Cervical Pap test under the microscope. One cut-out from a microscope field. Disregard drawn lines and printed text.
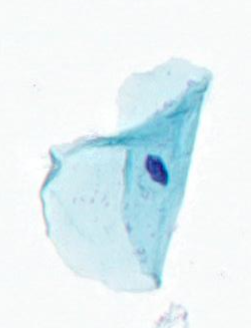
{"finding": "superficial squamous cell(s)", "category": "normal cellular component"}